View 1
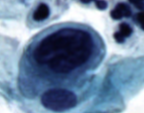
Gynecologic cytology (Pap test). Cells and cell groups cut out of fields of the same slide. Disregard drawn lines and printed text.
{"finding": "HSIL", "category": "epithelial cell abnormality, squamous"}
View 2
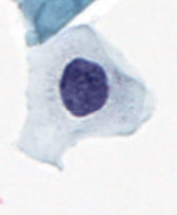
{"finding": "LSIL", "category": "epithelial cell abnormality, squamous"}
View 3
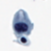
{"finding": "HSIL", "category": "epithelial cell abnormality, squamous"}
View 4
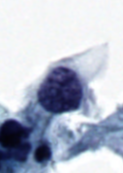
{"finding": "HSIL", "category": "epithelial cell abnormality, squamous"}
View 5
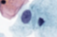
{"finding": "ASC-US", "category": "epithelial cell abnormality, squamous"}
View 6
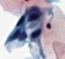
{"finding": "HSIL", "category": "epithelial cell abnormality, squamous"}